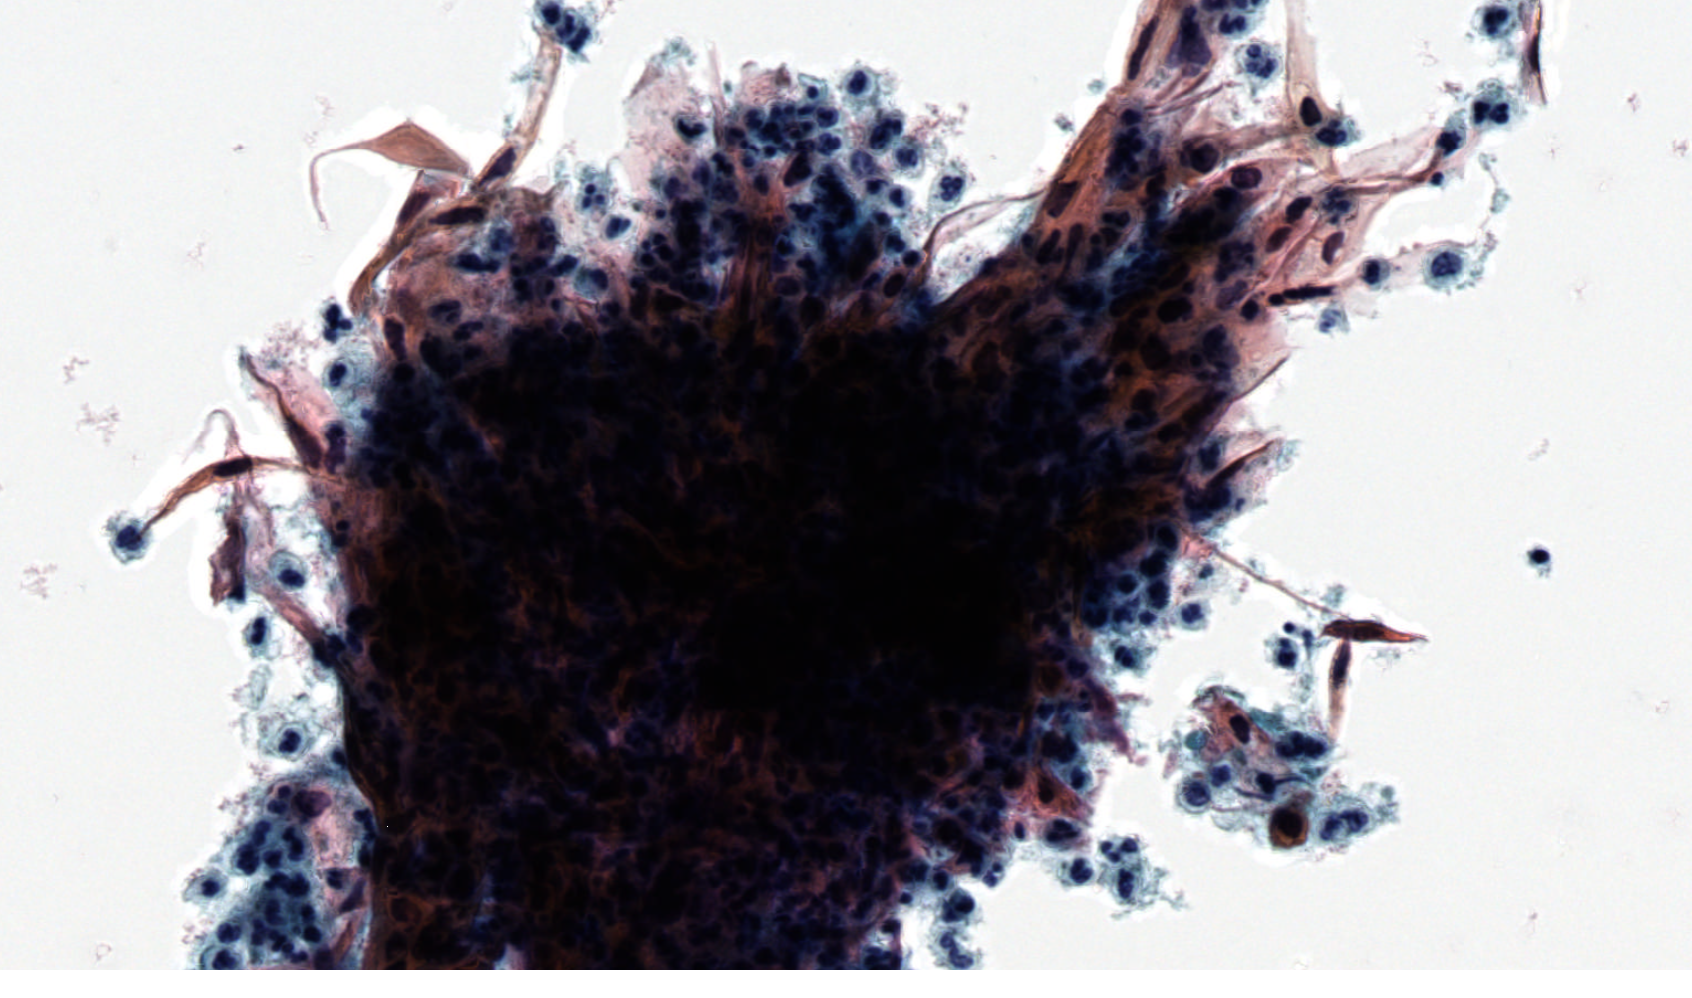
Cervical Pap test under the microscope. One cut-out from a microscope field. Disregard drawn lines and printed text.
Seen here: squamous cell carcinoma (SCC) (category: epithelial cell abnormality, squamous).